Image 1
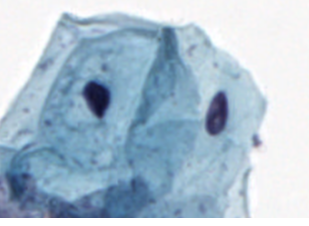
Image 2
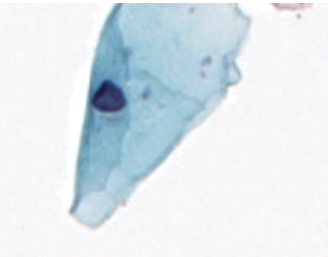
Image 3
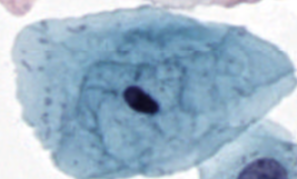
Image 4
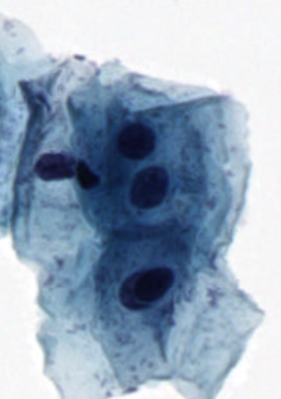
Cervical cytology, Papanicolaou stain.
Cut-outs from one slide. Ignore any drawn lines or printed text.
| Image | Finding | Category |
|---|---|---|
| 1 | superficial squamous cell(s) | normal cellular component |
| 2 | superficial squamous cell(s) | normal cellular component |
| 3 | superficial squamous cell(s) | normal cellular component |
| 4 | atypical squamous cells of undetermined significance (ASC-US) | epithelial cell abnormality, squamous |